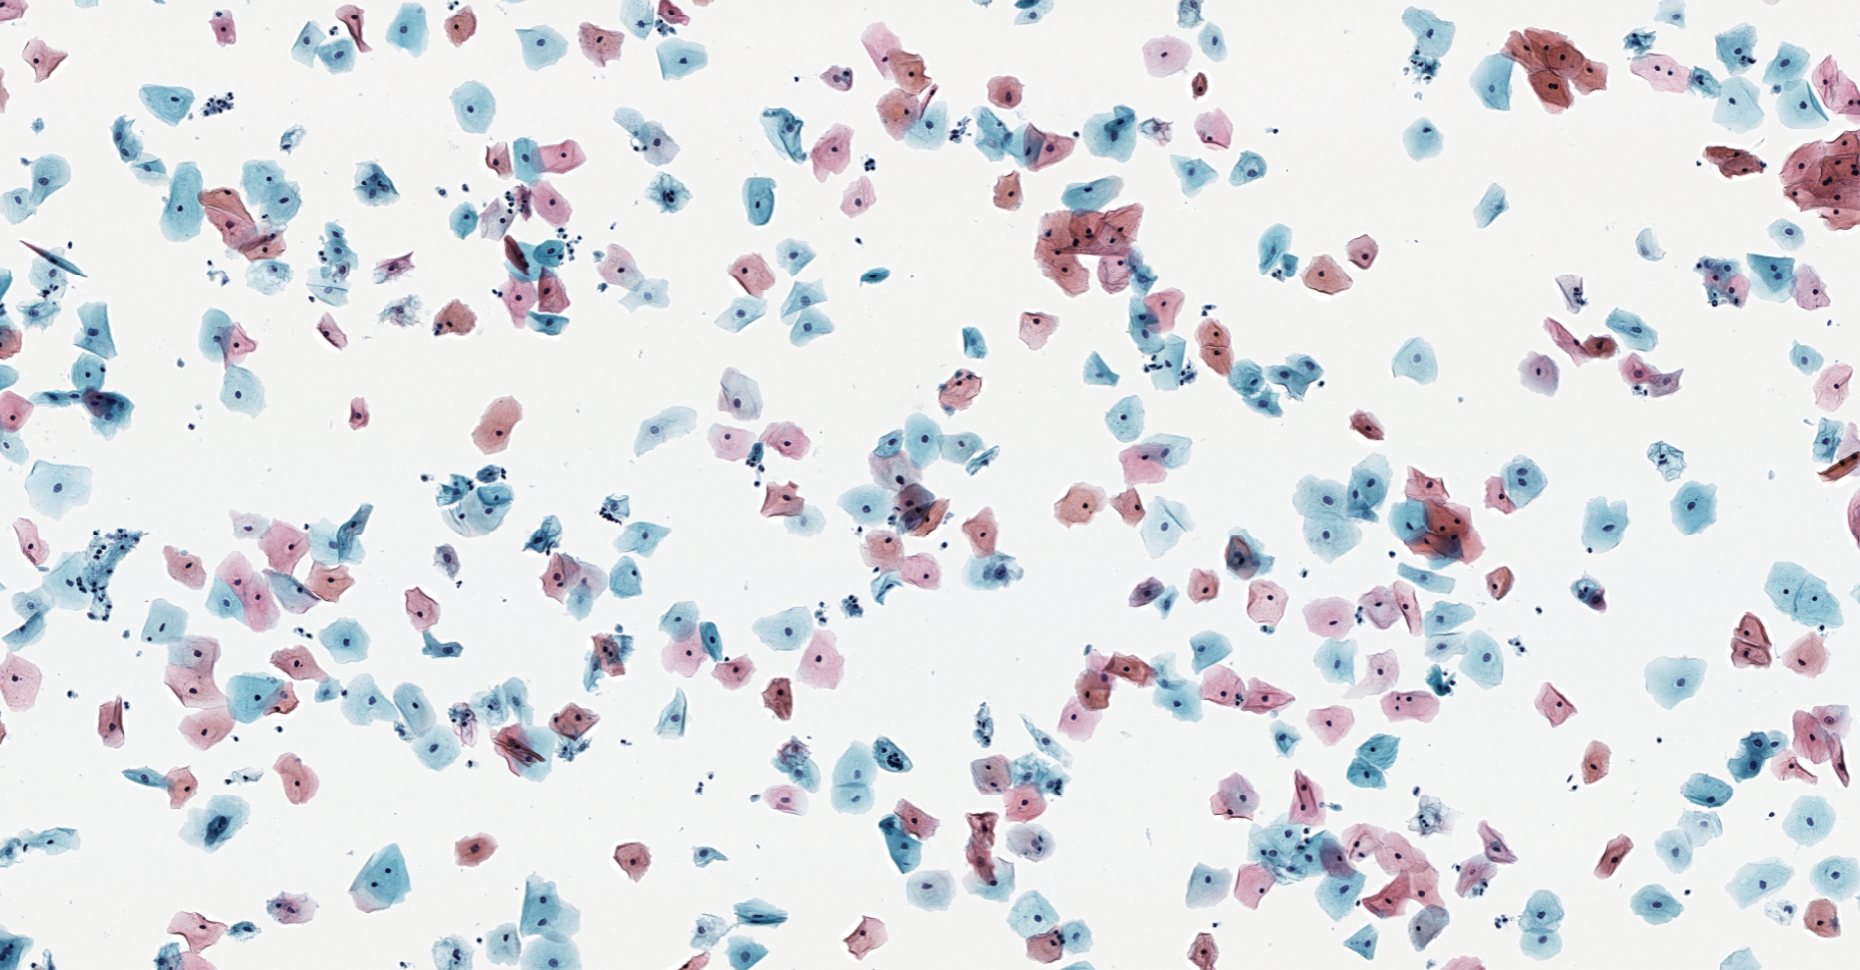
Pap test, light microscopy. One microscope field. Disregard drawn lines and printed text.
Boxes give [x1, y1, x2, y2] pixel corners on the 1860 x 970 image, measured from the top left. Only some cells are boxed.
Intermediate squamous cell(s) at [837, 402, 1054, 595]